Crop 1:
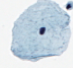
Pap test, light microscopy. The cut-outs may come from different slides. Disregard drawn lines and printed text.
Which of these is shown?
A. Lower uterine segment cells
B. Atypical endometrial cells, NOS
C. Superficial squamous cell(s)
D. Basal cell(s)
C. Superficial squamous cell(s)
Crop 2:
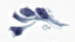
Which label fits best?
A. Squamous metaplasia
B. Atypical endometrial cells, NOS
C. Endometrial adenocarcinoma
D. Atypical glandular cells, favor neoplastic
D. Atypical glandular cells, favor neoplastic
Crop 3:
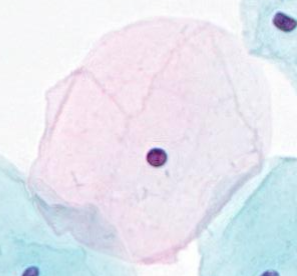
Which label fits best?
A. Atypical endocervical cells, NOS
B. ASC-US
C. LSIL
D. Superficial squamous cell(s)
D. Superficial squamous cell(s)